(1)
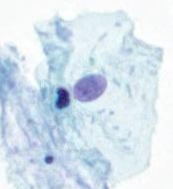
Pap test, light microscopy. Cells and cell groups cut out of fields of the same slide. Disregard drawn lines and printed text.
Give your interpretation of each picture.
Seen here: intermediate squamous cell(s) (category: normal cellular component).
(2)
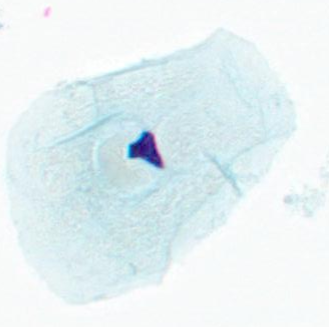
Superficial squamous cell(s).
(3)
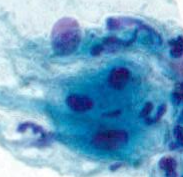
Atypical glandular cells, favor neoplastic.
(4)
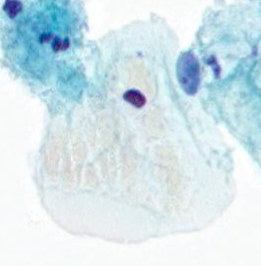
Interpretation: superficial squamous cell(s).